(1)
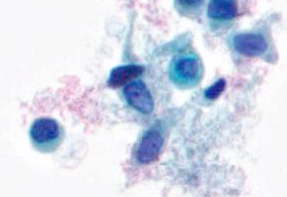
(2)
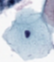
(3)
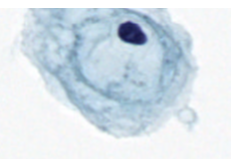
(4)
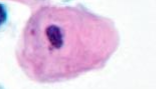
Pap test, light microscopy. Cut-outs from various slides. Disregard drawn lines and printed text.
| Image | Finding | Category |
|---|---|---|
| 1 | high-grade squamous intraepithelial lesion (HSIL) | epithelial cell abnormality, squamous |
| 2 | superficial squamous cell(s) | normal cellular component |
| 3 | intermediate squamous cell(s) | normal cellular component |
| 4 | intermediate squamous cell(s) | normal cellular component |